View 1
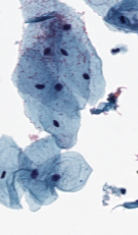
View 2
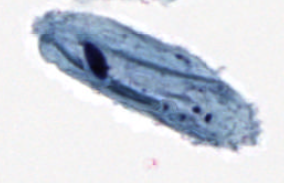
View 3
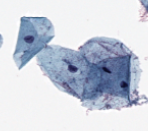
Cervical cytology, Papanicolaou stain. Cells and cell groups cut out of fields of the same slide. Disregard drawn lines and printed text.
{"view_1": "intermediate squamous cell(s)", "view_2": "superficial squamous cell(s)", "view_3": "intermediate squamous cell(s)"}